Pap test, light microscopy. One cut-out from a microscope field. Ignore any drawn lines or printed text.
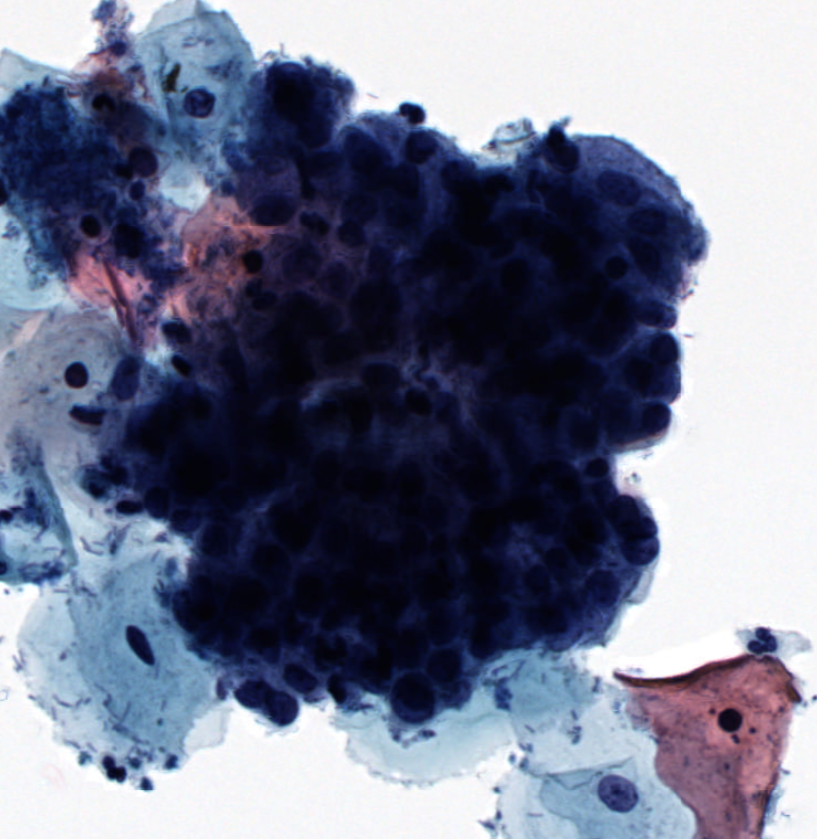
Endocervical cell(s). Category: normal cellular component.